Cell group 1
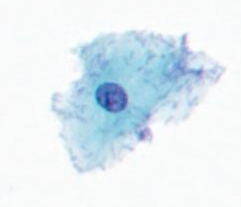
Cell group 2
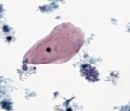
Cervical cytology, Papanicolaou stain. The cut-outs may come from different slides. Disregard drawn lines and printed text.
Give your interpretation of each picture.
Cell group 1: intermediate squamous cell(s)
Cell group 2: superficial squamous cell(s)